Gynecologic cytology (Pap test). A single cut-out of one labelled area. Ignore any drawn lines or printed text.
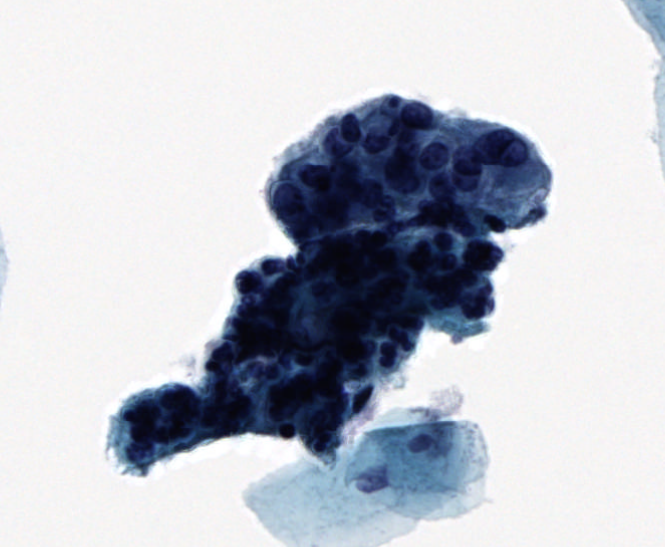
{"finding": "endocervical cell(s)", "category": "normal cellular component"}